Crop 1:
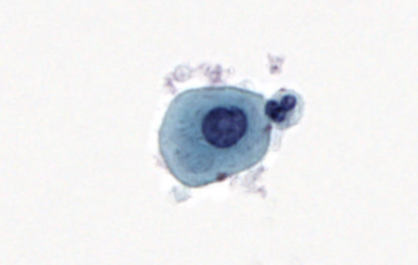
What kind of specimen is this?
Cervical cytology, Papanicolaou stain.
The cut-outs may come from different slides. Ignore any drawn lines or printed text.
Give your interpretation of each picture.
Low-grade squamous intraepithelial lesion (LSIL). Category: epithelial cell abnormality, squamous.
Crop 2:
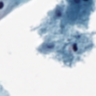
The finding here is Trichomonas vaginalis.
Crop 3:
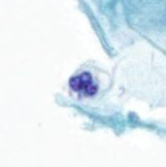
Read as polymorphonuclear neutrophil(s).
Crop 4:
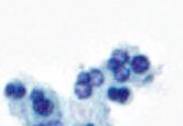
Interpretation: polymorphonuclear neutrophil(s).
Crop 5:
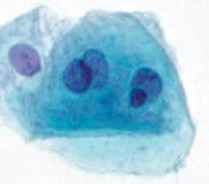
This shows intermediate squamous cell(s).